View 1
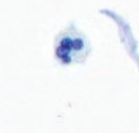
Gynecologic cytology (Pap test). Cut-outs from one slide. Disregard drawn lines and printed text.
Finding: neutrophil(s)
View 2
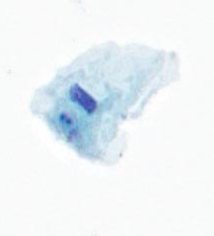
Finding: intermediate squamous cell(s)
Category: normal cellular component
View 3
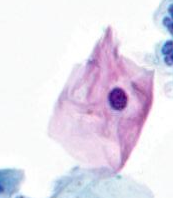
Finding: keratotic change
Category: non-neoplastic finding
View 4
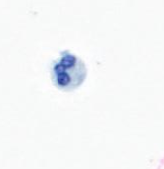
Finding: neutrophil(s)
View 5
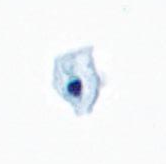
Finding: histiocyte(s)
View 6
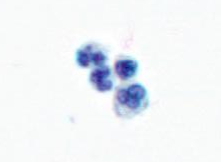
Finding: neutrophil(s)
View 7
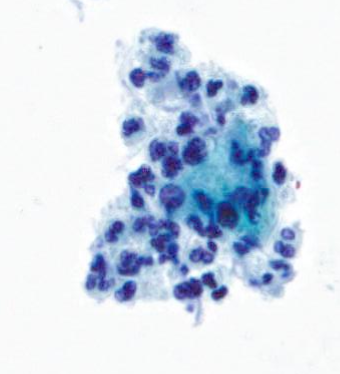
Finding: neutrophil(s)
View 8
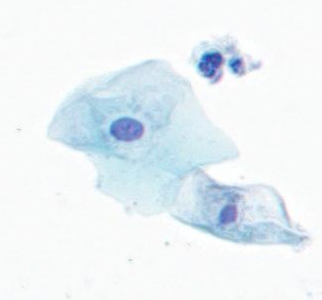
Finding: intermediate squamous cell(s)
Category: normal cellular component